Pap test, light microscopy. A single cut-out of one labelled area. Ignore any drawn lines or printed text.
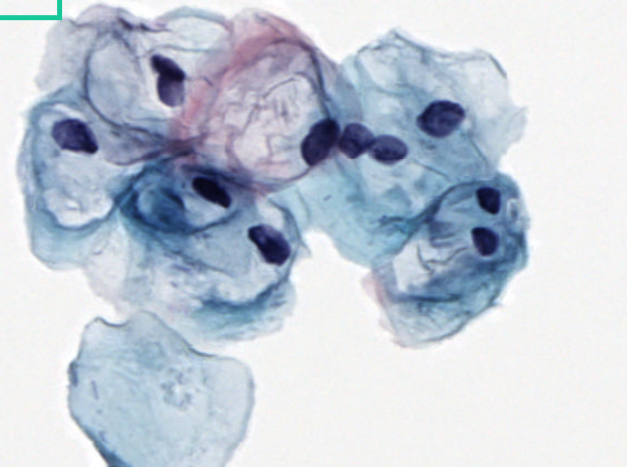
Read as ASC-US.